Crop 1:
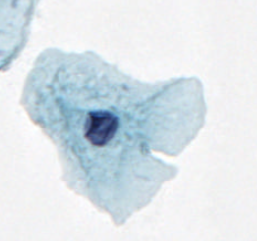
Cervical cytology, Papanicolaou stain.
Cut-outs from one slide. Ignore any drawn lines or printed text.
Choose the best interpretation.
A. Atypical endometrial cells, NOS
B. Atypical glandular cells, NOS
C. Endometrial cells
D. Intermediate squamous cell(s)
D. Intermediate squamous cell(s)
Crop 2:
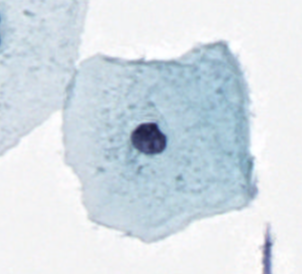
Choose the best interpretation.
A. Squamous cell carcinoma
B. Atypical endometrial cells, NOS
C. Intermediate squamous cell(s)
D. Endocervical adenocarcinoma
C. Intermediate squamous cell(s)
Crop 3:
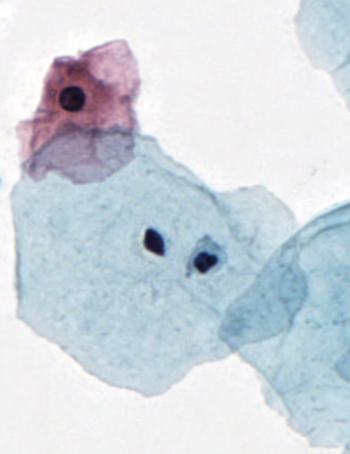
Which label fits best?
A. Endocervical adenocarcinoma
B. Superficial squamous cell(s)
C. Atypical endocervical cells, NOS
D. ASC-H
B. Superficial squamous cell(s)